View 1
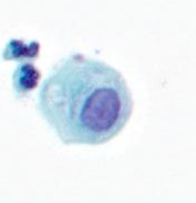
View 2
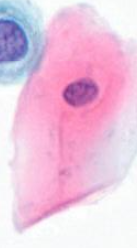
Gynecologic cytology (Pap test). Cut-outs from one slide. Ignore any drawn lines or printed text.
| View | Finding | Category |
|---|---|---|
| 1 | ASC-H | epithelial cell abnormality, squamous |
| 2 | keratotic change | non-neoplastic finding |